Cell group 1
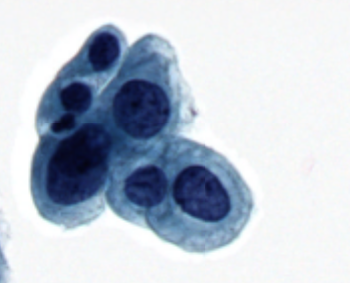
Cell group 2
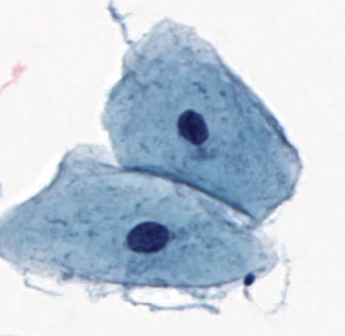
Cervical Pap test under the microscope.
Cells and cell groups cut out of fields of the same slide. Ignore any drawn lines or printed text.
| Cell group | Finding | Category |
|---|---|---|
| 1 | LSIL | epithelial cell abnormality, squamous |
| 2 | intermediate squamous cell(s) | normal cellular component |